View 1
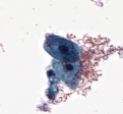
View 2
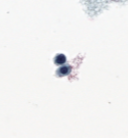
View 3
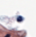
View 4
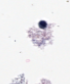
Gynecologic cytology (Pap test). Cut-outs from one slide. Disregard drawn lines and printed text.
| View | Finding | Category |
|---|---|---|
| 1 | squamous metaplasia | non-neoplastic finding |
| 2 | atypical squamous cells, cannot exclude HSIL (ASC-H) | epithelial cell abnormality, squamous |
| 3 | lymphocyte(s) | - |
| 4 | lymphocyte(s) | - |